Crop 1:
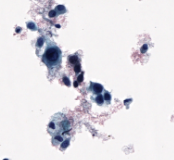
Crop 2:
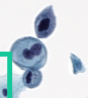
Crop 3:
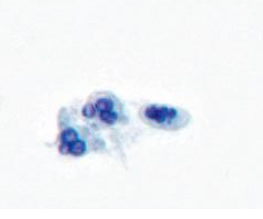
Papanicolaou-stained cervical cytology.
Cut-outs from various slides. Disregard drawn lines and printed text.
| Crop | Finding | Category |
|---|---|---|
| 1 | squamous cell carcinoma (SCC) | epithelial cell abnormality, squamous |
| 2 | HSIL | epithelial cell abnormality, squamous |
| 3 | polymorphonuclear neutrophil(s) | - |